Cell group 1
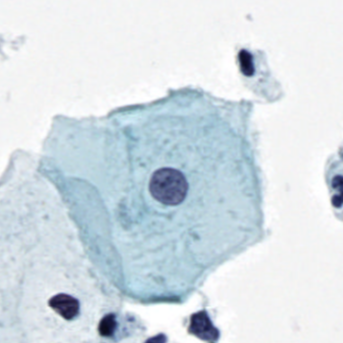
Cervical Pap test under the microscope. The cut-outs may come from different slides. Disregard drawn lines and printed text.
The finding here is intermediate squamous cell(s).
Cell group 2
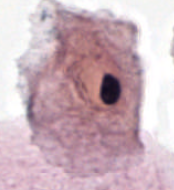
Seen here: superficial squamous cell(s) (category: normal cellular component).
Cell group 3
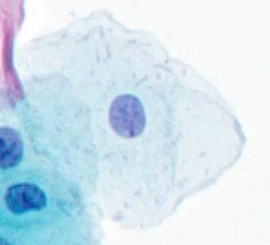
Read as intermediate squamous cell(s).